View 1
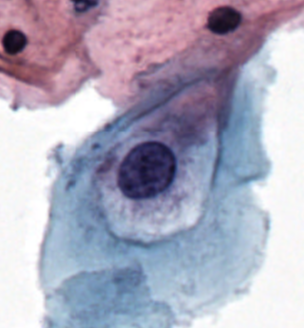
Cervical cytology, Papanicolaou stain.
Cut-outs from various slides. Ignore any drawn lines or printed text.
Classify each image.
Read as LSIL.
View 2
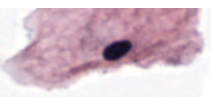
Superficial squamous cell(s). Category: normal cellular component.